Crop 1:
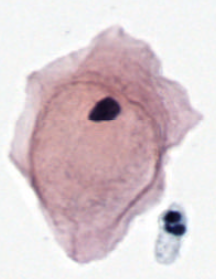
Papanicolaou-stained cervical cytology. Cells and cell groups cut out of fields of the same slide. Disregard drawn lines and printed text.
Read as superficial squamous cell(s).
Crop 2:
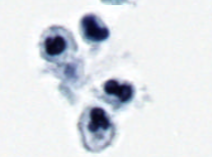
Neutrophil(s).
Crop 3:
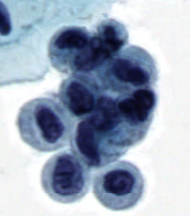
This shows atypical squamous cells, cannot exclude HSIL (ASC-H).
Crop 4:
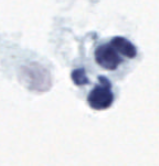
Neutrophil(s).